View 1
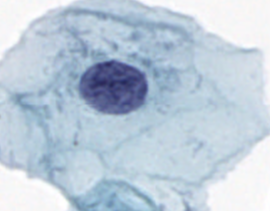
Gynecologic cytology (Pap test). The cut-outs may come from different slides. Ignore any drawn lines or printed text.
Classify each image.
This shows intermediate squamous cell(s).
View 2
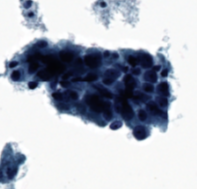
Seen here: endocervical glandular cell(s) (category: normal cellular component).
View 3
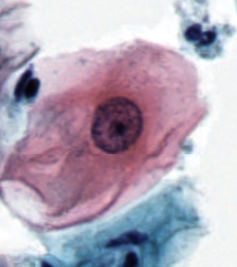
Seen here: squamous cell(s) with repair (category: non-neoplastic finding).
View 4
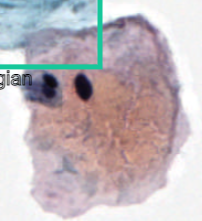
Superficial squamous cell(s). Category: normal cellular component.
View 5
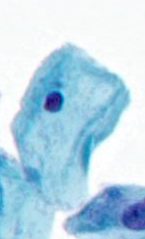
Interpretation: intermediate squamous cell(s).